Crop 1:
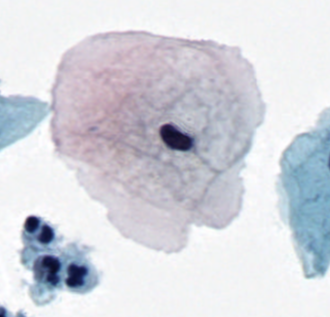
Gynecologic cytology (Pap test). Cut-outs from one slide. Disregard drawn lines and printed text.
The finding here is superficial squamous cell(s).
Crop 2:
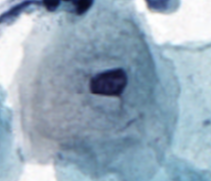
Intermediate squamous cell(s).
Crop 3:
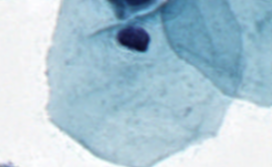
Interpretation: superficial squamous cell(s).
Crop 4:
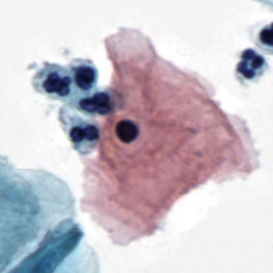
Superficial squamous cell(s).
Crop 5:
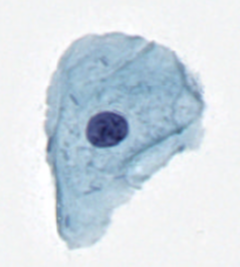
Intermediate squamous cell(s).
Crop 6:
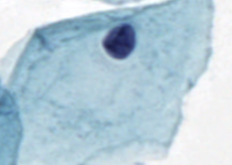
This shows intermediate squamous cell(s).